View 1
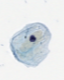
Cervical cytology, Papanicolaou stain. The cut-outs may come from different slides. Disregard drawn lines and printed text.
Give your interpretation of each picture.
Superficial squamous cell(s).
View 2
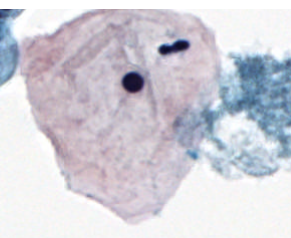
The finding here is superficial squamous cell(s).
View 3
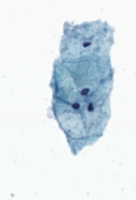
Seen here: Gardnerella vaginalis (category: organism).
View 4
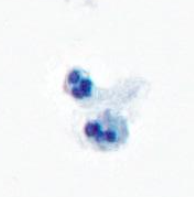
The finding here is neutrophil(s).
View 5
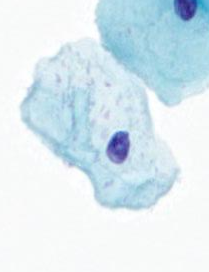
Read as intermediate squamous cell(s).
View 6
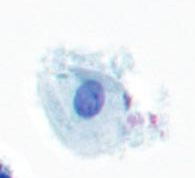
Read as intermediate squamous cell(s).